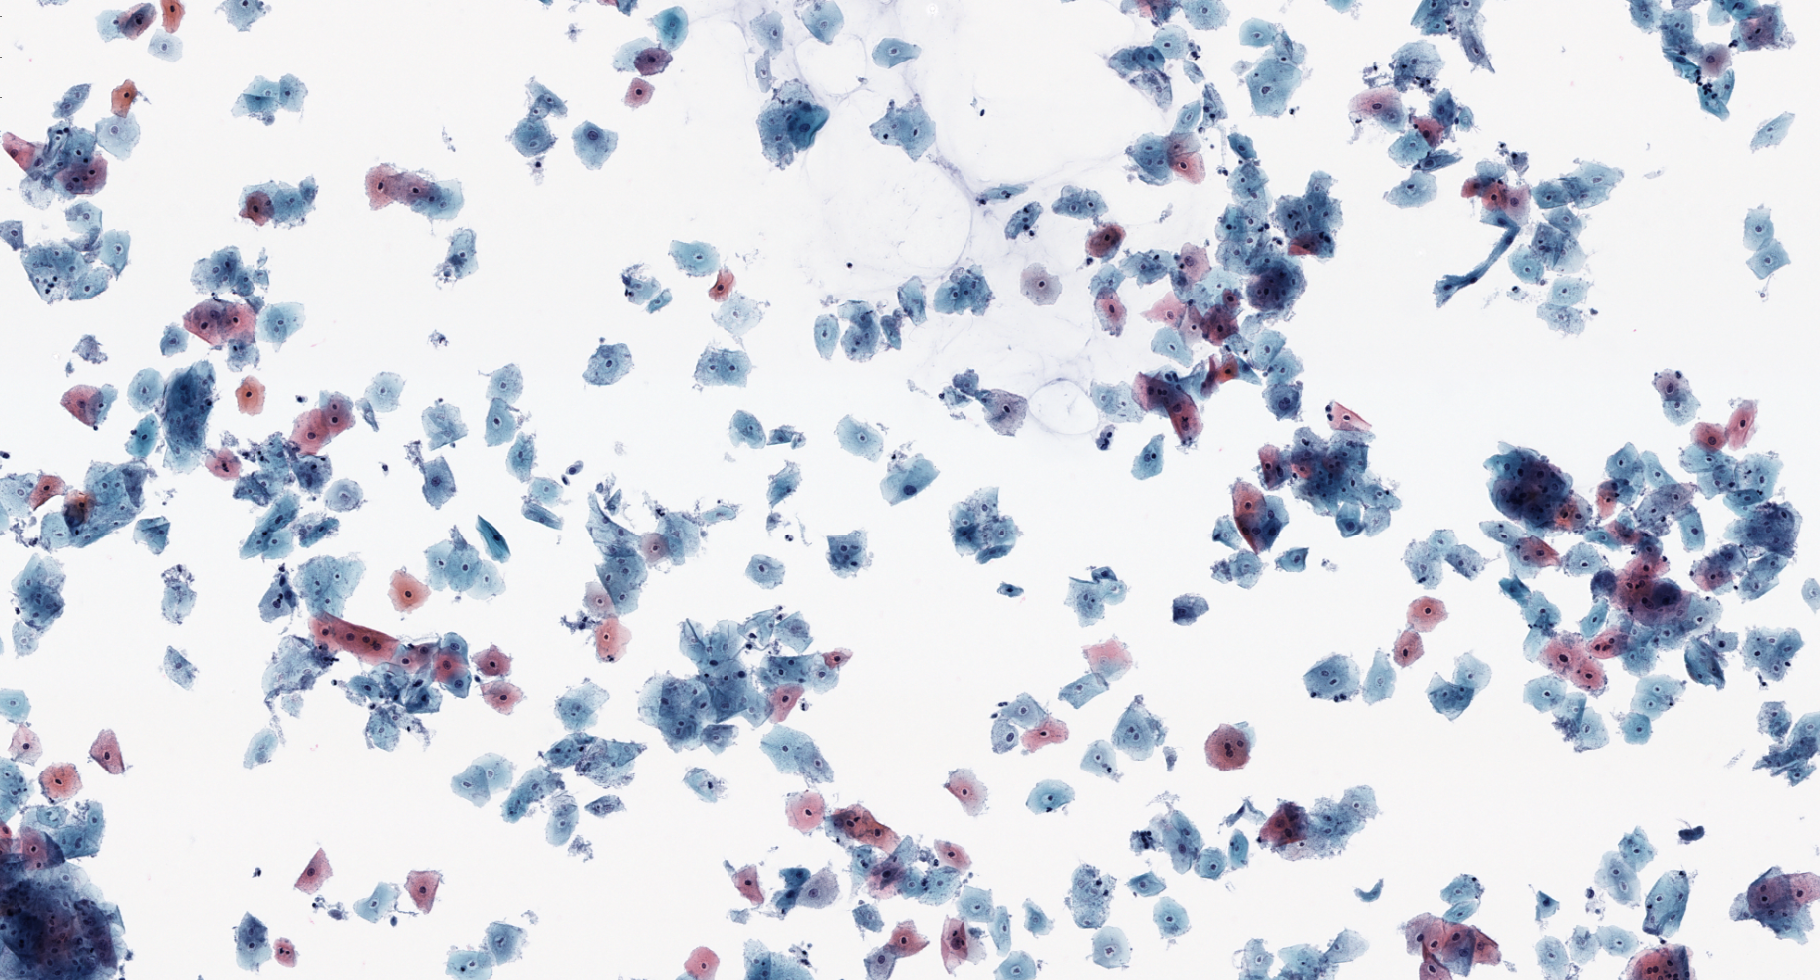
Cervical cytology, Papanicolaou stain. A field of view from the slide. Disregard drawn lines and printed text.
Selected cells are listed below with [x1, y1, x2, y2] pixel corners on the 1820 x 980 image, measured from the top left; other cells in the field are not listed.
1. Squamous cell(s) with a perinuclear halo: [452, 383, 547, 462]
2. Squamous cell(s) with a perinuclear halo: [744, 668, 824, 733]
3. Squamous cell(s) with a perinuclear halo: [799, 385, 916, 487]